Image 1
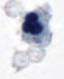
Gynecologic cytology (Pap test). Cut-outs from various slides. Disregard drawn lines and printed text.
Neutrophil(s).
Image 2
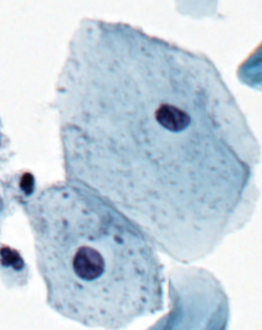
Intermediate squamous cell(s).
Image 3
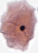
The finding here is superficial squamous cell(s).
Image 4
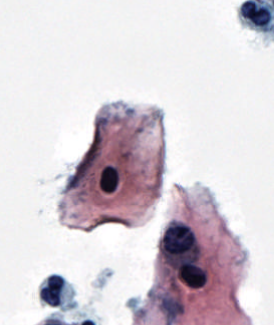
Seen here: superficial squamous cell(s) (category: normal cellular component).
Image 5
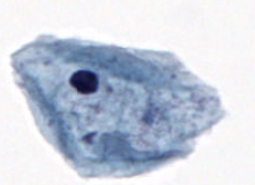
Superficial squamous cell(s). Category: normal cellular component.
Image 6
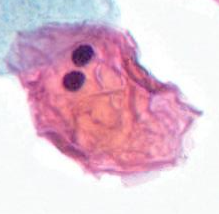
Interpretation: superficial squamous cell(s).
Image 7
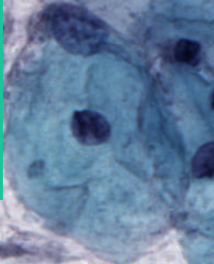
Read as intermediate squamous cell(s).
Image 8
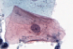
This shows superficial squamous cell(s).